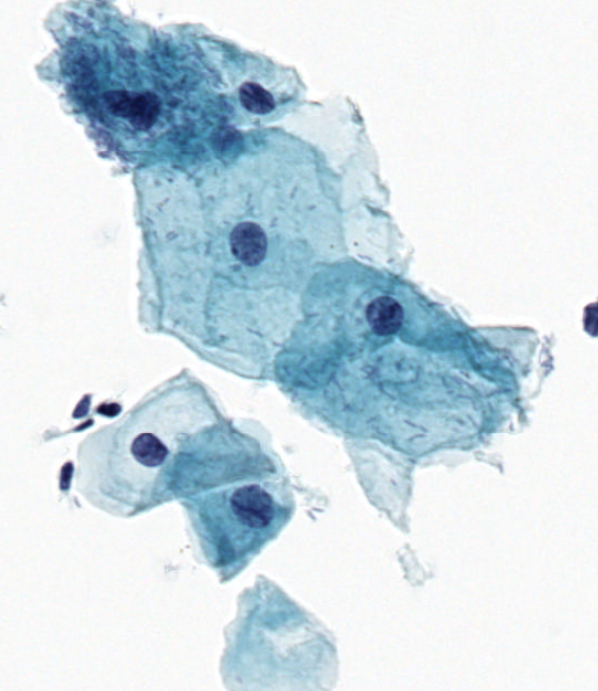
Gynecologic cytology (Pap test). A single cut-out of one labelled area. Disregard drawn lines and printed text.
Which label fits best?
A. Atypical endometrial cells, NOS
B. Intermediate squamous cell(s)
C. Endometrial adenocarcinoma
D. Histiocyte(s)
B. Intermediate squamous cell(s)